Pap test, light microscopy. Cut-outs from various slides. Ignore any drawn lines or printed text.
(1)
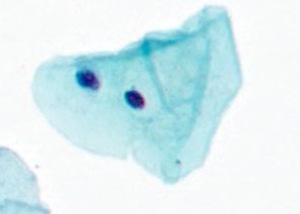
Read as superficial squamous cell(s).
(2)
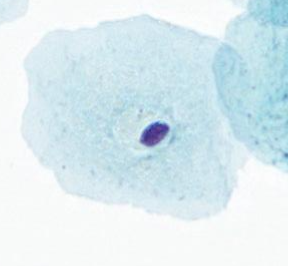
Interpretation: superficial squamous cell(s).
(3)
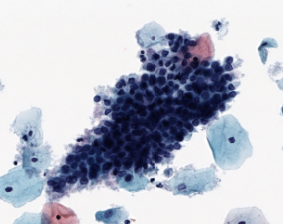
Seen here: endocervical glandular cell(s) (category: normal cellular component).
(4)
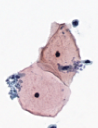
Read as superficial squamous cell(s).
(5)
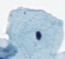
The finding here is superficial squamous cell(s).
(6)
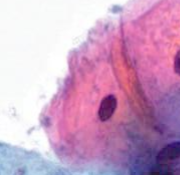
Interpretation: superficial squamous cell(s).